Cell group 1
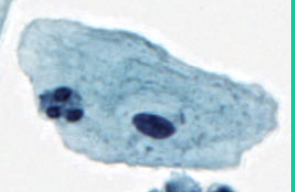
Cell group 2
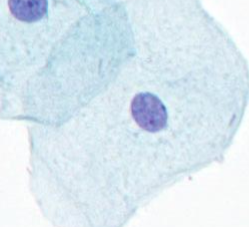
Cervical cytology, Papanicolaou stain.
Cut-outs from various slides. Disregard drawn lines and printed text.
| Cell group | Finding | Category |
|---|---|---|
| 1 | intermediate squamous cell(s) | normal cellular component |
| 2 | intermediate squamous cell(s) | normal cellular component |